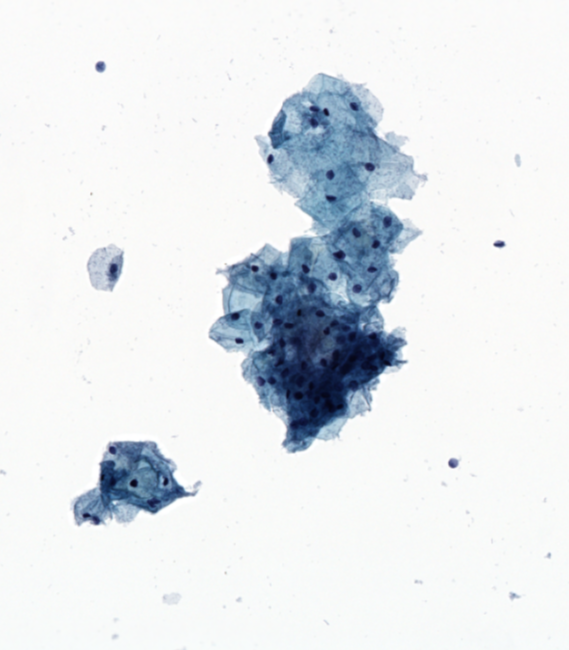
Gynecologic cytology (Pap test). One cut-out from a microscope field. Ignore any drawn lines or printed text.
This shows intermediate squamous cell(s).